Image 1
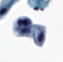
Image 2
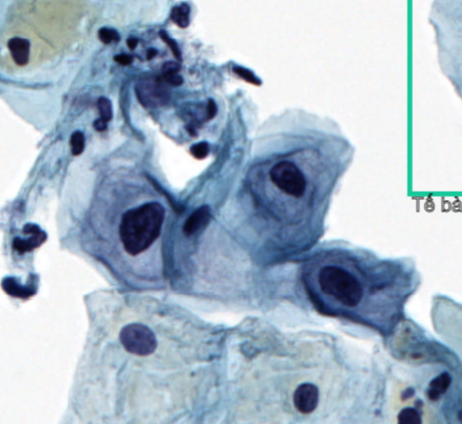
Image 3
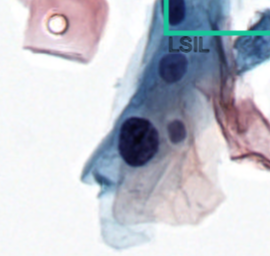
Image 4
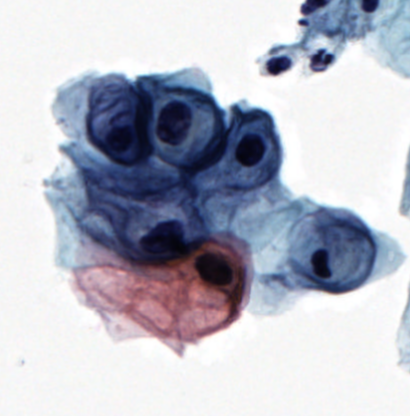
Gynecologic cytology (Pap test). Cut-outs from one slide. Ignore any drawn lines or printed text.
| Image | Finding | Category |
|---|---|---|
| 1 | atypical squamous cells of undetermined significance (ASC-US) | epithelial cell abnormality, squamous |
| 2 | LSIL | epithelial cell abnormality, squamous |
| 3 | LSIL | epithelial cell abnormality, squamous |
| 4 | LSIL | epithelial cell abnormality, squamous |